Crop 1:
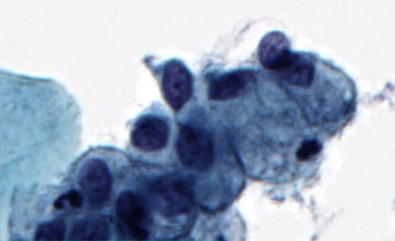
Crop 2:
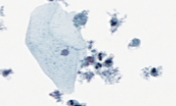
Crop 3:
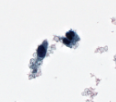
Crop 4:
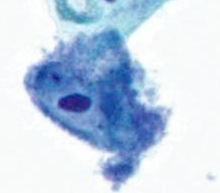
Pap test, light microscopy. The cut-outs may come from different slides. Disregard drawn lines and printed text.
Crop 1: endocervical glandular cell(s)
Crop 2: intermediate squamous cell(s)
Crop 3: atypical glandular cells, not otherwise specified (AGC-NOS)
Crop 4: Gardnerella vaginalis